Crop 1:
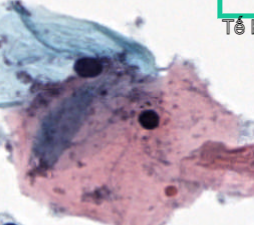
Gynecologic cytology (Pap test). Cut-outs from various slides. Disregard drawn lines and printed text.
Superficial squamous cell(s). Category: normal cellular component.
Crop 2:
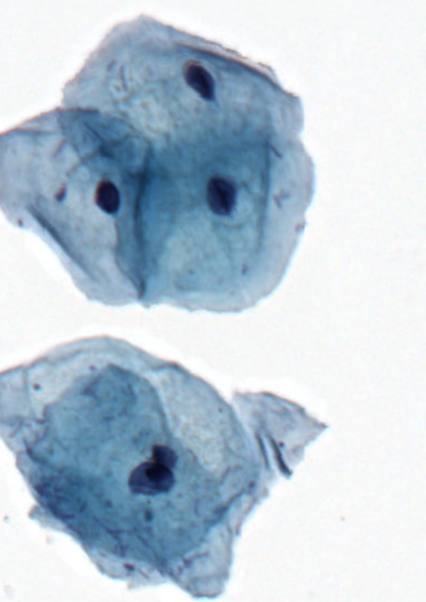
Seen here: intermediate squamous cell(s) (category: normal cellular component).